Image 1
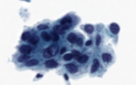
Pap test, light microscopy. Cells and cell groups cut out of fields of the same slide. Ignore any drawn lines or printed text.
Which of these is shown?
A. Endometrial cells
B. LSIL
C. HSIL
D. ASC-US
C. HSIL
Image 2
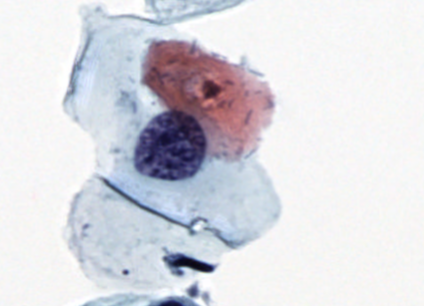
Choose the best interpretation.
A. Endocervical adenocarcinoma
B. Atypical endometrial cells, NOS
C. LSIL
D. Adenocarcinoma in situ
C. LSIL
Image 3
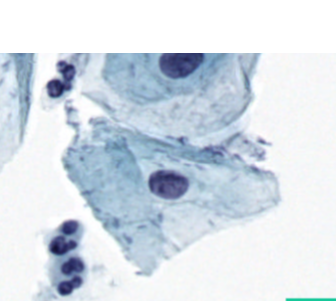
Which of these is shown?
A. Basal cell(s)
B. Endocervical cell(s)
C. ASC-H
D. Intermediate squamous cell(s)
D. Intermediate squamous cell(s)